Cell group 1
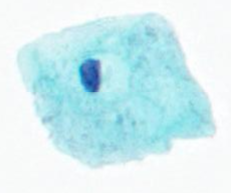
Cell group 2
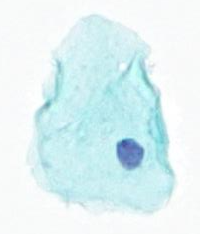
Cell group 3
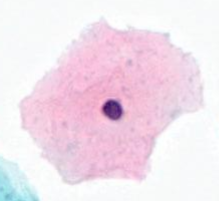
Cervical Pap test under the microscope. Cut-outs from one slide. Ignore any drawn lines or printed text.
Cell group 1: intermediate squamous cell(s)
Cell group 2: intermediate squamous cell(s)
Cell group 3: superficial squamous cell(s)